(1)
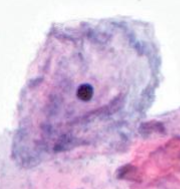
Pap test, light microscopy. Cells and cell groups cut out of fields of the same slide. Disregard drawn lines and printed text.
Finding: Gardnerella vaginalis (shift in flora suggestive of bacterial vaginosis)
Category: organism
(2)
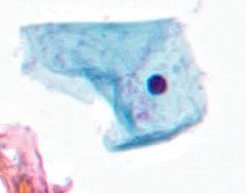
Finding: superficial squamous cell(s)
Category: normal cellular component
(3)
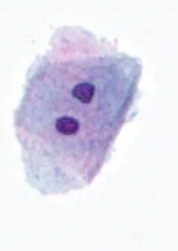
Finding: Gardnerella vaginalis (shift in flora suggestive of bacterial vaginosis)
Category: organism
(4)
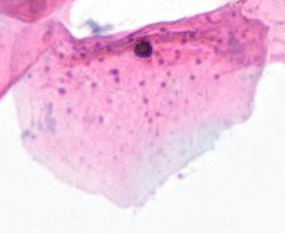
Finding: superficial squamous cell(s)
Category: normal cellular component
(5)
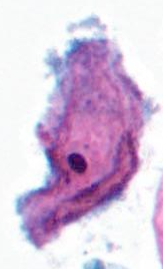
Finding: Gardnerella vaginalis (shift in flora suggestive of bacterial vaginosis)
Category: organism
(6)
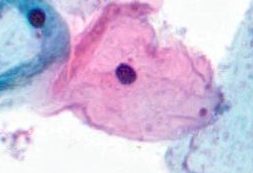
Finding: superficial squamous cell(s)
Category: normal cellular component
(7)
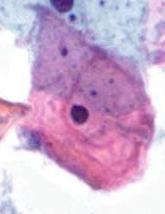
Finding: superficial squamous cell(s)
Category: normal cellular component
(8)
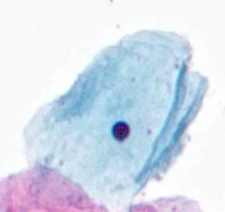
Finding: superficial squamous cell(s)
Category: normal cellular component